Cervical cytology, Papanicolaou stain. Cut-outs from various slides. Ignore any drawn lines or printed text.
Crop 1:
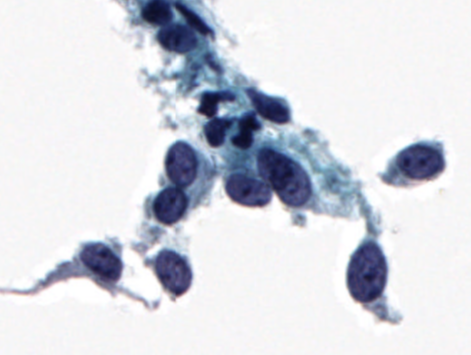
{"finding": "ASC-H", "category": "epithelial cell abnormality, squamous"}
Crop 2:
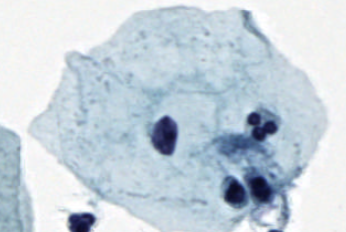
{"finding": "intermediate squamous cell(s)", "category": "normal cellular component"}
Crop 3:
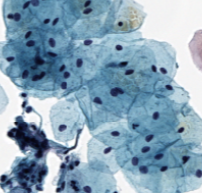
{"finding": "intermediate squamous cell(s)", "category": "normal cellular component"}
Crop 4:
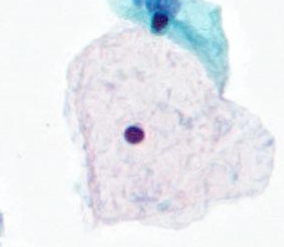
{"finding": "superficial squamous cell(s)", "category": "normal cellular component"}
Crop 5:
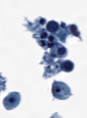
{"finding": "parabasal cell(s)", "category": "normal cellular component"}
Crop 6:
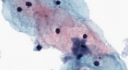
{"finding": "superficial squamous cell(s)", "category": "normal cellular component"}
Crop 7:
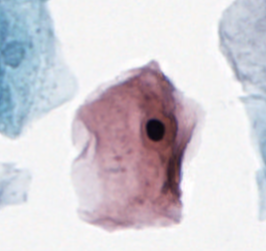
{"finding": "superficial squamous cell(s)", "category": "normal cellular component"}
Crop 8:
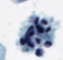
{"finding": "endocervical cell(s)", "category": "normal cellular component"}